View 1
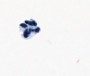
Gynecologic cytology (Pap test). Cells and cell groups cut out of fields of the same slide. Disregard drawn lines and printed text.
Finding: neutrophil(s)
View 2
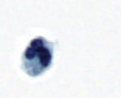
Finding: neutrophil(s)
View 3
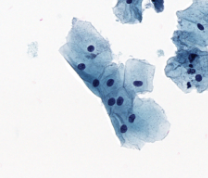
Finding: intermediate squamous cell(s)
Category: normal cellular component
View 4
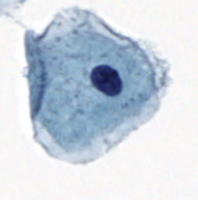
Finding: intermediate squamous cell(s)
Category: normal cellular component
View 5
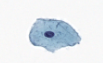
Finding: intermediate squamous cell(s)
Category: normal cellular component
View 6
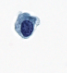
Finding: squamous metaplasia
Category: non-neoplastic finding
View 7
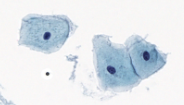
Finding: intermediate squamous cell(s)
Category: normal cellular component
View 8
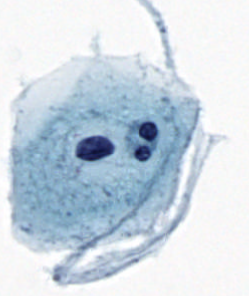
Finding: intermediate squamous cell(s)
Category: normal cellular component